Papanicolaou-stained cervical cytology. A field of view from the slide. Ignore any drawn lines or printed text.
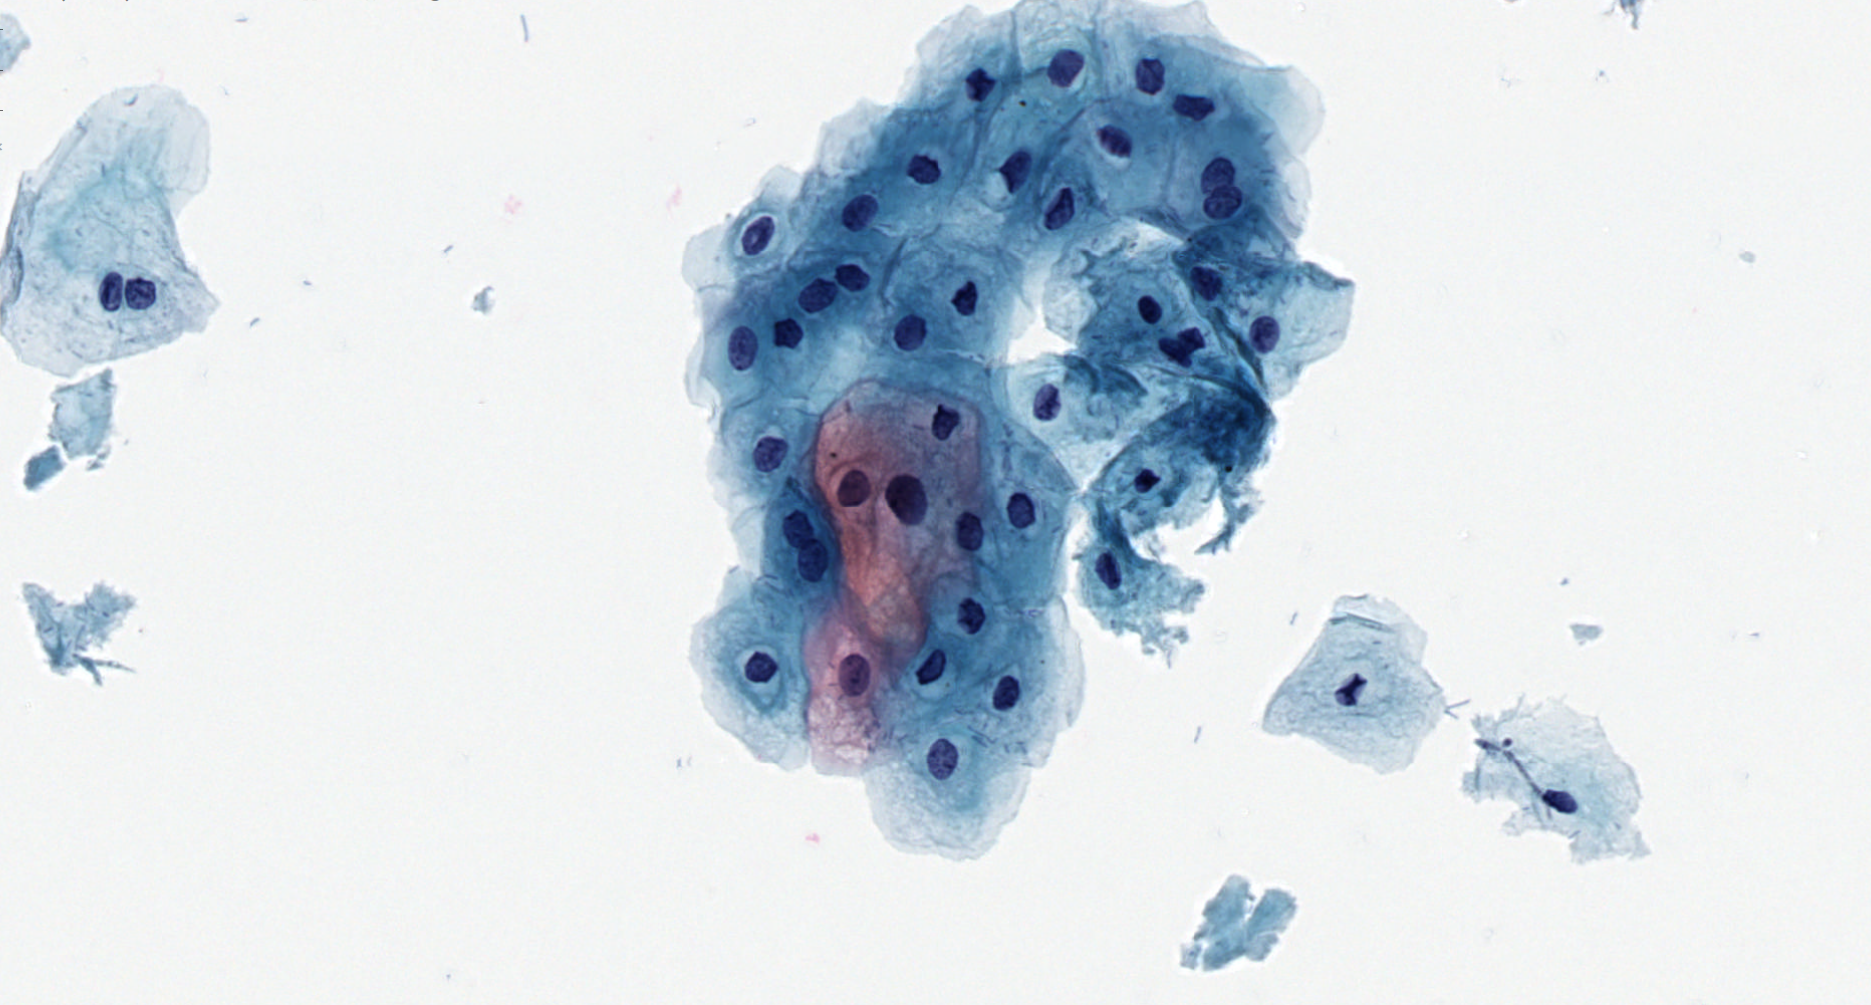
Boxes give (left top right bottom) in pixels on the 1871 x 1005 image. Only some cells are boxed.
1. Superficial squamous cell(s): (1250 546 1446 836)
2. Candida spp.: (1454 675 1671 874)